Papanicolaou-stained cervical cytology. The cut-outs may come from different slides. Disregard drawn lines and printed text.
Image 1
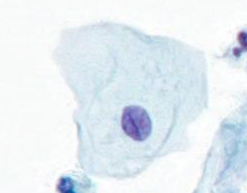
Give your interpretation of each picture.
The finding here is intermediate squamous cell(s).
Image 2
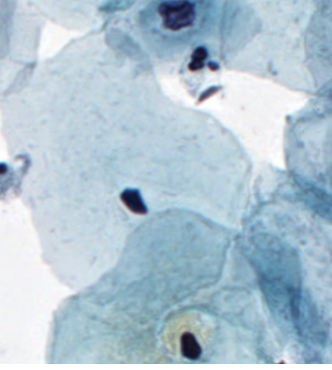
Interpretation: superficial squamous cell(s).
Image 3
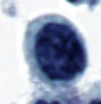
The finding here is ASC-H.